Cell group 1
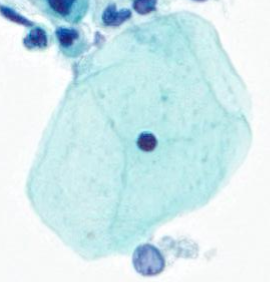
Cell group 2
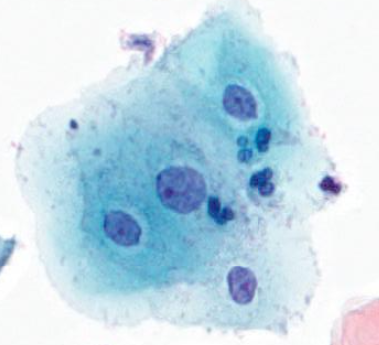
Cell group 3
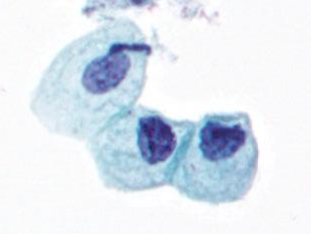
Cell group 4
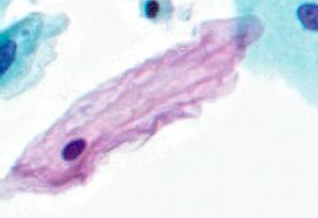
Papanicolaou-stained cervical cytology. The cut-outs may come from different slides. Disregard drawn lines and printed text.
Cell group 1: superficial squamous cell(s)
Cell group 2: intermediate squamous cell(s)
Cell group 3: low-grade squamous intraepithelial lesion (LSIL)
Cell group 4: superficial squamous cell(s)